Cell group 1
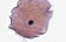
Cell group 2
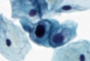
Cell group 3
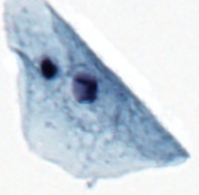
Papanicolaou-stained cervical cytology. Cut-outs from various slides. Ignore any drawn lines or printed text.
Cell group 1: superficial squamous cell(s)
Cell group 2: LSIL
Cell group 3: superficial squamous cell(s)